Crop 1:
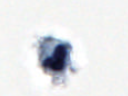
Cervical cytology, Papanicolaou stain.
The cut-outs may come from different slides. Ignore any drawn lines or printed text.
This shows polymorphonuclear neutrophil(s).
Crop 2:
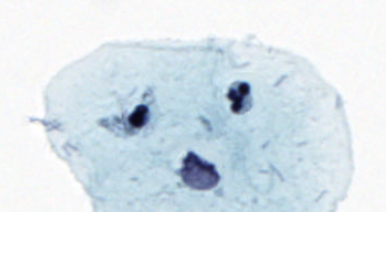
This shows intermediate squamous cell(s).
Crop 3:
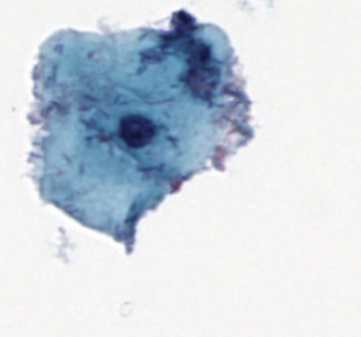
Seen here: intermediate squamous cell(s) (category: normal cellular component).
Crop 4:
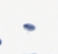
Interpretation: Trichomonas vaginalis.
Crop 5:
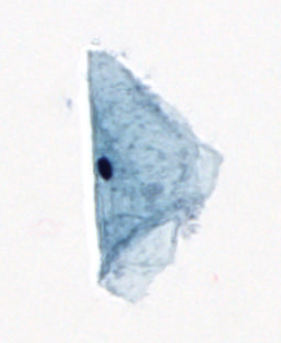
Superficial squamous cell(s).